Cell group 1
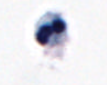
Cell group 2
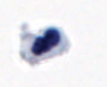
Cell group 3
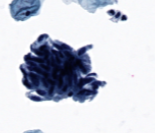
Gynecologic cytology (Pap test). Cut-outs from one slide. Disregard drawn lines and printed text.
Cell group 1: neutrophil(s)
Cell group 2: neutrophil(s)
Cell group 3: endocervical cell(s)